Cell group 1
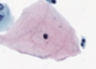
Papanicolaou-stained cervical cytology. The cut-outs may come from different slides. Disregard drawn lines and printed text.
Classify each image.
Superficial squamous cell(s). Category: normal cellular component.
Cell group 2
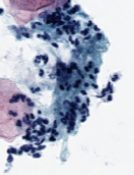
Interpretation: polymorphonuclear neutrophil(s).
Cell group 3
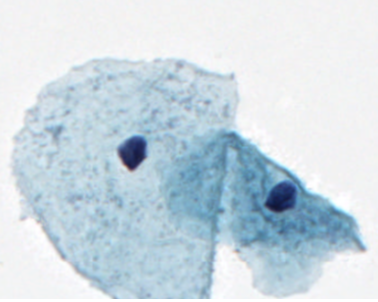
Seen here: intermediate squamous cell(s) (category: normal cellular component).
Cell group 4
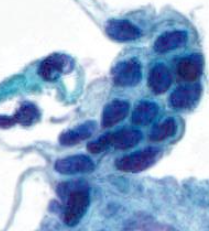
HSIL. Category: epithelial cell abnormality, squamous.